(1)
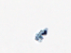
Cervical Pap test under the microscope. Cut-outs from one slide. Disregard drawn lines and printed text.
{"finding": "neutrophil(s)"}
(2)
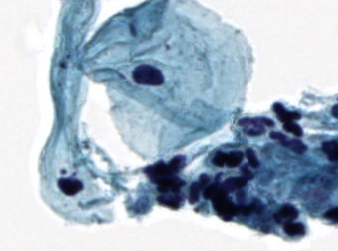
{"finding": "intermediate squamous cell(s)", "category": "normal cellular component"}